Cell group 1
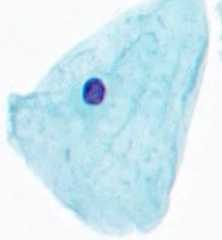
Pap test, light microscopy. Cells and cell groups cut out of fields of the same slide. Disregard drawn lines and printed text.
Read as superficial squamous cell(s).
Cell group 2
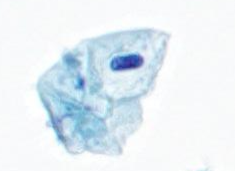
Superficial squamous cell(s). Category: normal cellular component.
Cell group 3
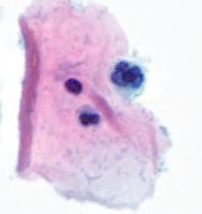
Superficial squamous cell(s).
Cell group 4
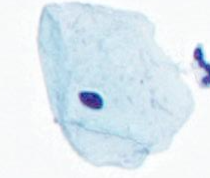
Interpretation: superficial squamous cell(s).
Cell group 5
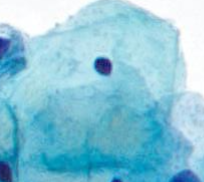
Interpretation: superficial squamous cell(s).
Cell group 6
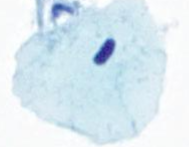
This shows superficial squamous cell(s).